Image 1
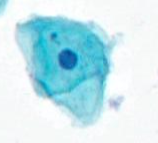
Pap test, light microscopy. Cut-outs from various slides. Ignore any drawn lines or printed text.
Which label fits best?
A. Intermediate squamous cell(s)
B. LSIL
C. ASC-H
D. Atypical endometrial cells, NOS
A. Intermediate squamous cell(s)
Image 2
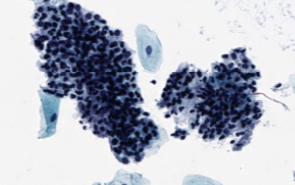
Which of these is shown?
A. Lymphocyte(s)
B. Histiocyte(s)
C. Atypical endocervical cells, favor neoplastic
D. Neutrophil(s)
D. Neutrophil(s)